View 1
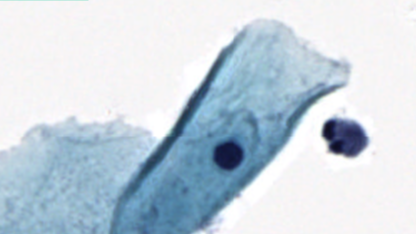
Cervical Pap test under the microscope.
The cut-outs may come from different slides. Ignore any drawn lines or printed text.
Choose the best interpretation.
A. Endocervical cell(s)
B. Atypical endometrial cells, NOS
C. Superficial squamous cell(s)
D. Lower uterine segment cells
C. Superficial squamous cell(s)
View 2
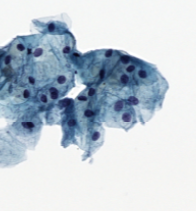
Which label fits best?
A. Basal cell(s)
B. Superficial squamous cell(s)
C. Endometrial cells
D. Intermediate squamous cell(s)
D. Intermediate squamous cell(s)
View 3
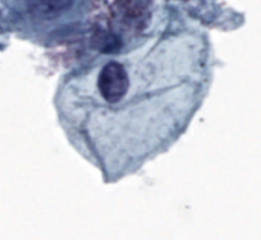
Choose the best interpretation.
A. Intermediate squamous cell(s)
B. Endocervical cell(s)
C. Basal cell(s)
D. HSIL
A. Intermediate squamous cell(s)